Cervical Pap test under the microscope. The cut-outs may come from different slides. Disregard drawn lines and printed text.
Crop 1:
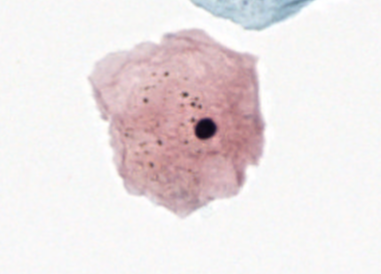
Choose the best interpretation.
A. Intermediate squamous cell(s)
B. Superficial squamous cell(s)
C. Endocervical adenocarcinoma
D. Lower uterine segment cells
B. Superficial squamous cell(s)
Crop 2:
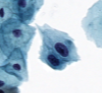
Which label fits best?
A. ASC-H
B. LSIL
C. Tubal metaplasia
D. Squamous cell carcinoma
B. LSIL
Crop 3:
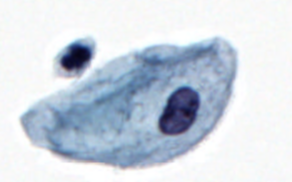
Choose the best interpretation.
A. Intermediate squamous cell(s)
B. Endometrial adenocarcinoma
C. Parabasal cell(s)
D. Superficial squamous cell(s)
A. Intermediate squamous cell(s)